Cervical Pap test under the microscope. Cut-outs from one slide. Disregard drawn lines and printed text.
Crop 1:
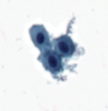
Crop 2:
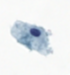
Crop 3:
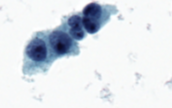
Crop 1: parabasal cell(s)
Crop 2: intermediate squamous cell(s)
Crop 3: atypical endocervical cells, not otherwise specified